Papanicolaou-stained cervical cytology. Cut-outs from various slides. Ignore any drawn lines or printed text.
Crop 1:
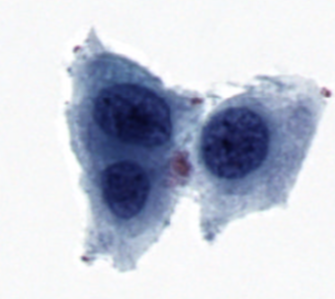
The finding here is atypical squamous cells, cannot exclude HSIL (ASC-H).
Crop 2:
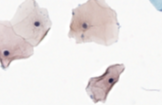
This shows superficial squamous cell(s).
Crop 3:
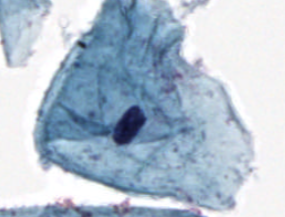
This shows intermediate squamous cell(s).
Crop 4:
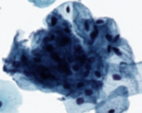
The finding here is intermediate squamous cell(s).
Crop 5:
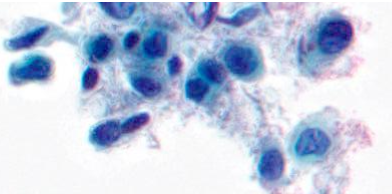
Read as HSIL.
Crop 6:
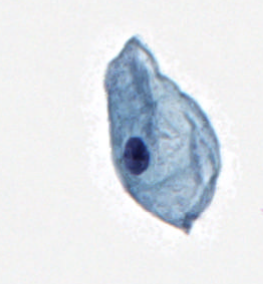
This shows intermediate squamous cell(s).
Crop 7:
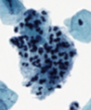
Read as neutrophil(s).
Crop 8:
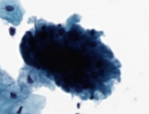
Endocervical glandular cell(s). Category: normal cellular component.